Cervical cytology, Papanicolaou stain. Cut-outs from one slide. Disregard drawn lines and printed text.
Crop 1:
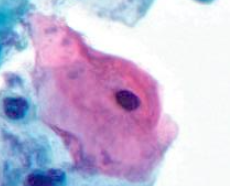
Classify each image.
This shows superficial squamous cell(s).
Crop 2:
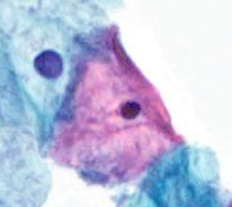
Seen here: superficial squamous cell(s) (category: normal cellular component).
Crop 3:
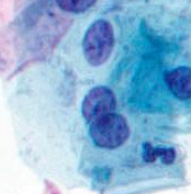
Seen here: atypical squamous cells of undetermined significance (ASC-US) (category: epithelial cell abnormality, squamous).
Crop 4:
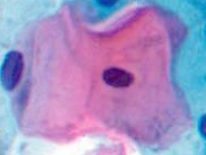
Superficial squamous cell(s). Category: normal cellular component.